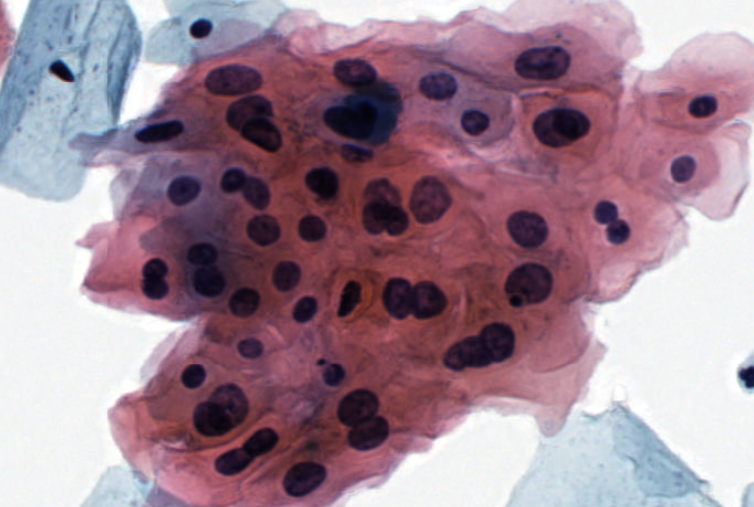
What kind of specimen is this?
Gynecologic cytology (Pap test).
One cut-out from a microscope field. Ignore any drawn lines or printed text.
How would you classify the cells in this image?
Low-grade squamous intraepithelial lesion (LSIL). Category: epithelial cell abnormality, squamous.